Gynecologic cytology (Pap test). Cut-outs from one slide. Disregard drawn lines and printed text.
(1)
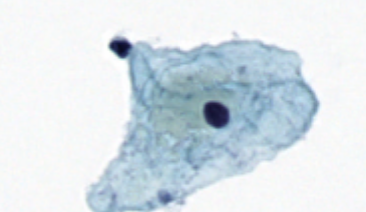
Interpretation: intermediate squamous cell(s).
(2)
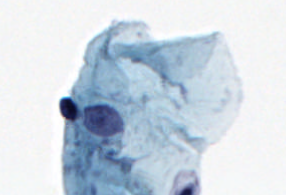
Read as intermediate squamous cell(s).
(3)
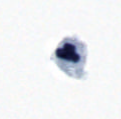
Neutrophil(s).
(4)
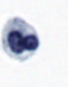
Read as neutrophil(s).
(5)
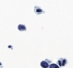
Neutrophil(s).
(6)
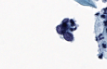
This shows high-grade squamous intraepithelial lesion (HSIL).